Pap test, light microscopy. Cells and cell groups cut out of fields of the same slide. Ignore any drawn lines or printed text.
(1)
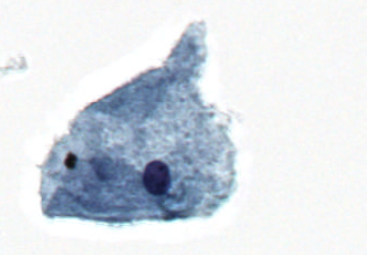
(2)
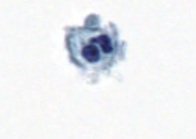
Image 1: intermediate squamous cell(s)
Image 2: polymorphonuclear neutrophil(s)